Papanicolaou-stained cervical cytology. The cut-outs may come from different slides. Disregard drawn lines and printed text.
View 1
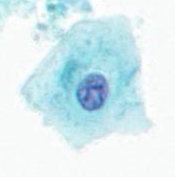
The finding here is intermediate squamous cell(s).
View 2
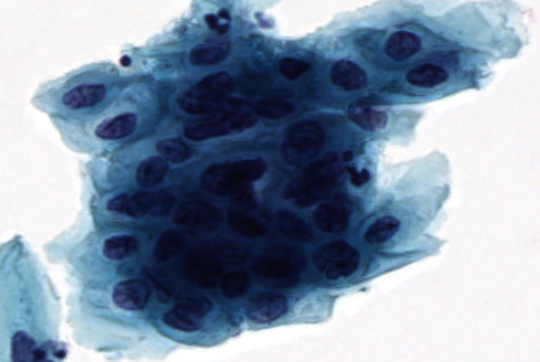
The finding here is HSIL.
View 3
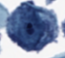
Shift in flora suggestive of bacterial vaginosis. Category: organism.
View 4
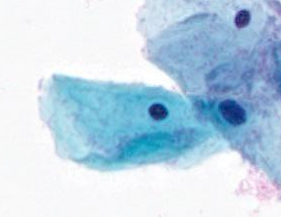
This shows intermediate squamous cell(s).
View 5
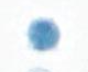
This shows Trichomonas vaginalis.
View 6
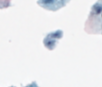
Trichomonas vaginalis.